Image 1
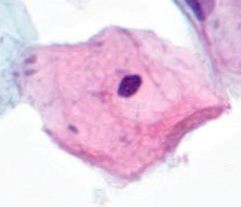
Gynecologic cytology (Pap test).
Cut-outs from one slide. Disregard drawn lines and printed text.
Superficial squamous cell(s). Category: normal cellular component.
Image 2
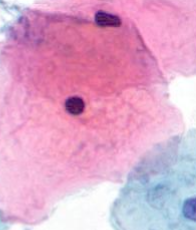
The finding here is superficial squamous cell(s).
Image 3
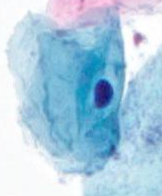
Interpretation: superficial squamous cell(s).
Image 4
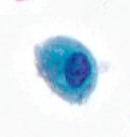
ASC-H. Category: epithelial cell abnormality, squamous.